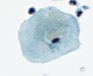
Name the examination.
Papanicolaou-stained cervical cytology.
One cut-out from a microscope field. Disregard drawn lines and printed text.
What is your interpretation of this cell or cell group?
Intermediate squamous cell(s). Category: normal cellular component.